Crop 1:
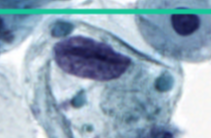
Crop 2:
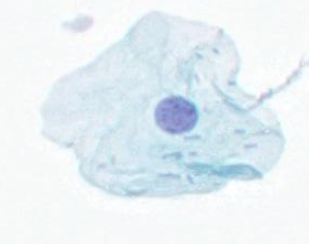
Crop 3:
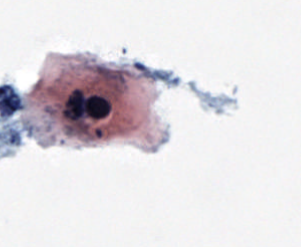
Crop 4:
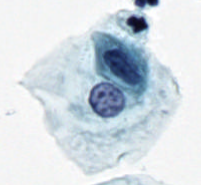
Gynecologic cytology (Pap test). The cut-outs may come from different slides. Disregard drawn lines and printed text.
Crop 1: HSIL
Crop 2: intermediate squamous cell(s)
Crop 3: superficial squamous cell(s)
Crop 4: intermediate squamous cell(s)